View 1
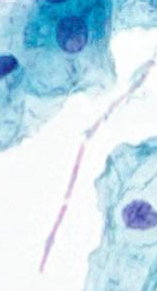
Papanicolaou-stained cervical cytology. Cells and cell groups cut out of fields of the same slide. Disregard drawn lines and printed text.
{"finding": "Candida spp.", "category": "organism"}
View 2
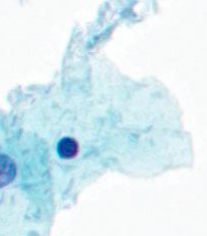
{"finding": "superficial squamous cell(s)", "category": "normal cellular component"}
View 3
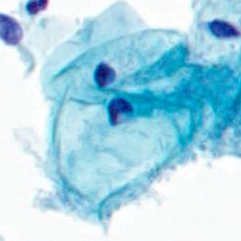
{"finding": "superficial squamous cell(s)", "category": "normal cellular component"}
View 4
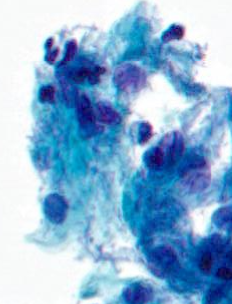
{"finding": "intermediate squamous cell(s)", "category": "normal cellular component"}